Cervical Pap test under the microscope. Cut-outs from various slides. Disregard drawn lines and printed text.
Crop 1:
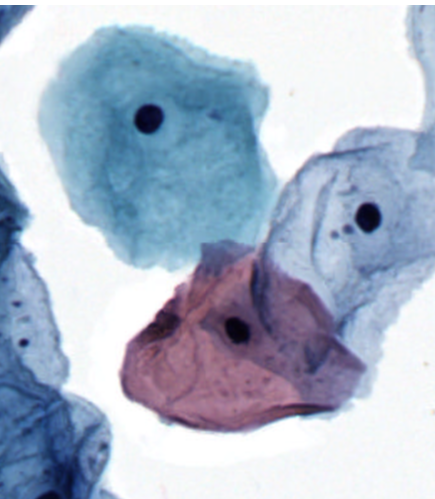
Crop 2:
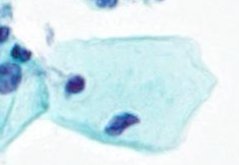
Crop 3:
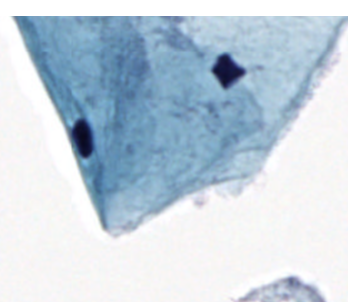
{"crop_1": "superficial squamous cell(s)", "crop_2": "ASC-US", "crop_3": "superficial squamous cell(s)"}